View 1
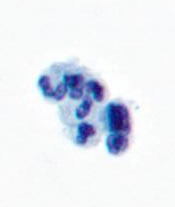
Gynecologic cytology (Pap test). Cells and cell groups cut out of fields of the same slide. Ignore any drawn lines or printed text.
Finding: neutrophil(s)
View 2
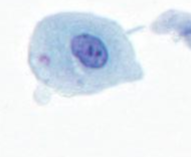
Finding: squamous metaplasia
Category: non-neoplastic finding
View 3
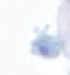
Finding: Trichomonas vaginalis
Category: organism
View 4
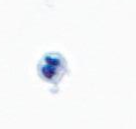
Finding: neutrophil(s)
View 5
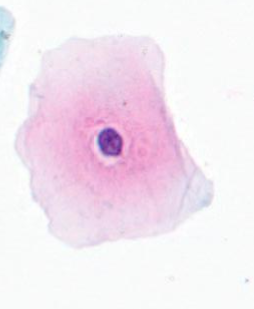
Finding: superficial squamous cell(s)
Category: normal cellular component